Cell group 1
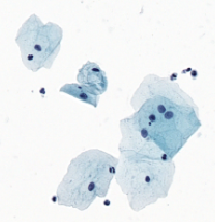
Pap test, light microscopy.
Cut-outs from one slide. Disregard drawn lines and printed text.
{"finding": "intermediate squamous cell(s)", "category": "normal cellular component"}
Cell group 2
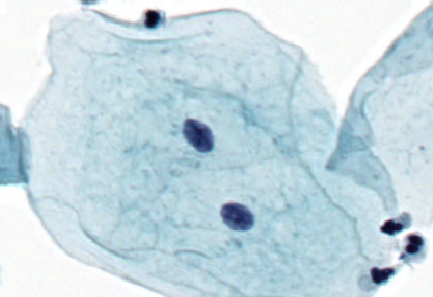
{"finding": "superficial squamous cell(s)", "category": "normal cellular component"}
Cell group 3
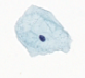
{"finding": "intermediate squamous cell(s)", "category": "normal cellular component"}
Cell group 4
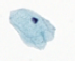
{"finding": "intermediate squamous cell(s)", "category": "normal cellular component"}
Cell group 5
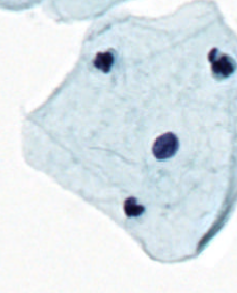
{"finding": "intermediate squamous cell(s)", "category": "normal cellular component"}
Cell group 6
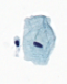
{"finding": "intermediate squamous cell(s)", "category": "normal cellular component"}